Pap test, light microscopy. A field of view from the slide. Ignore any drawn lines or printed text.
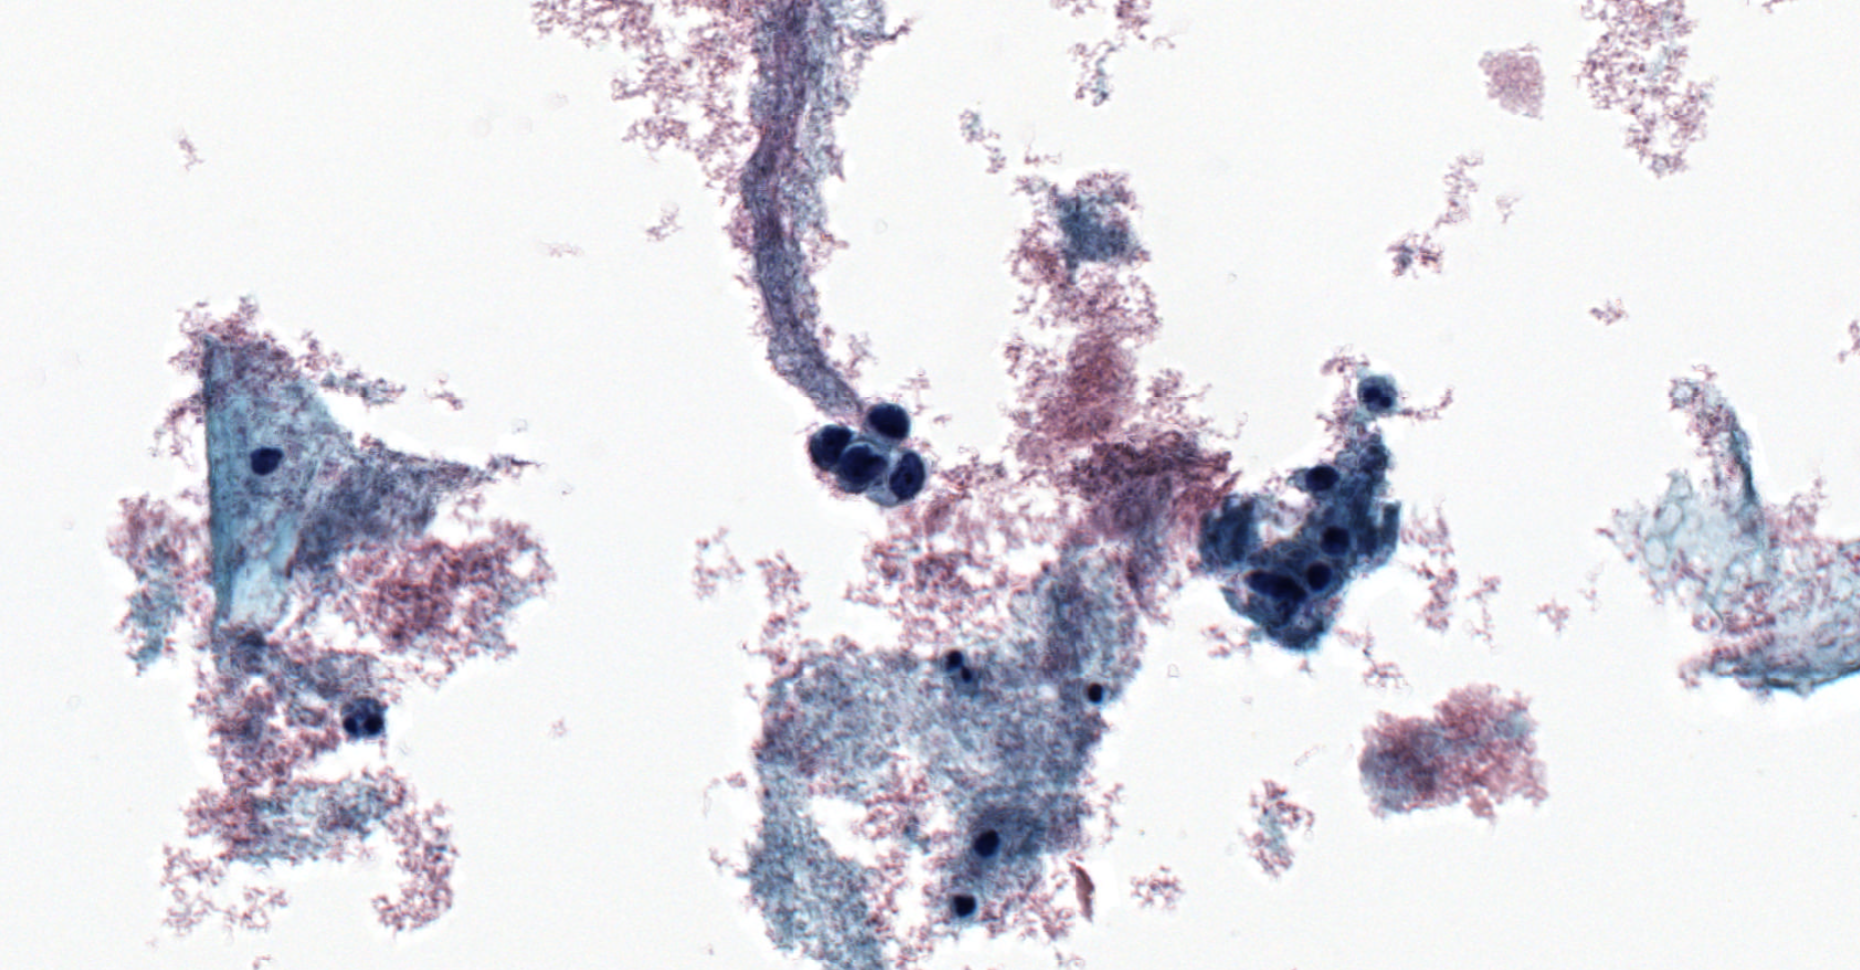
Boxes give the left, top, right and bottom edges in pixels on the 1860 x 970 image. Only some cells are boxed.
1. Intermediate squamous cell(s): left=182, top=302, right=456, bottom=617